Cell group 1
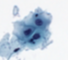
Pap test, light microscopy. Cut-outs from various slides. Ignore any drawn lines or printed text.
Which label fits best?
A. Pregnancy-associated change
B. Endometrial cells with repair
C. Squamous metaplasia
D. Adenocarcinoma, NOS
C. Squamous metaplasia
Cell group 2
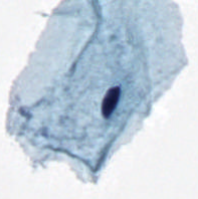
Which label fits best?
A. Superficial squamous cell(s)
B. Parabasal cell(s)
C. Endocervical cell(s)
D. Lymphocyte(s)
A. Superficial squamous cell(s)